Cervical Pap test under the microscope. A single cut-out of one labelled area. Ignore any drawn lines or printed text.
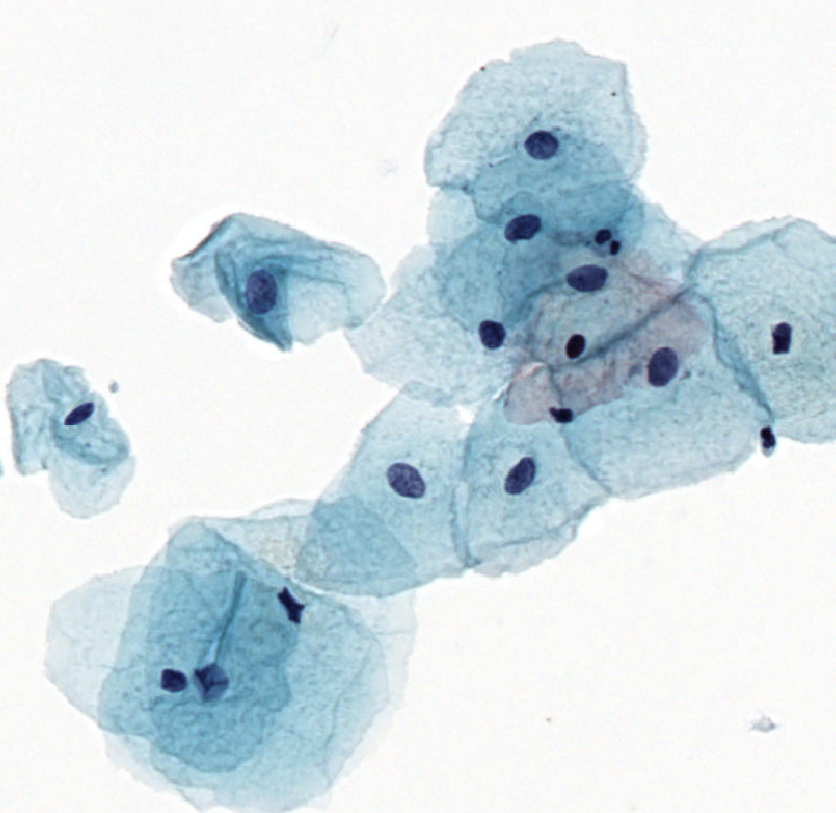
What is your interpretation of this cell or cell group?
The finding here is intermediate squamous cell(s).